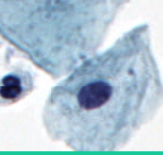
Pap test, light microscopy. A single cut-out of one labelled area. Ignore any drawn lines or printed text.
Intermediate squamous cell(s). Category: normal cellular component.